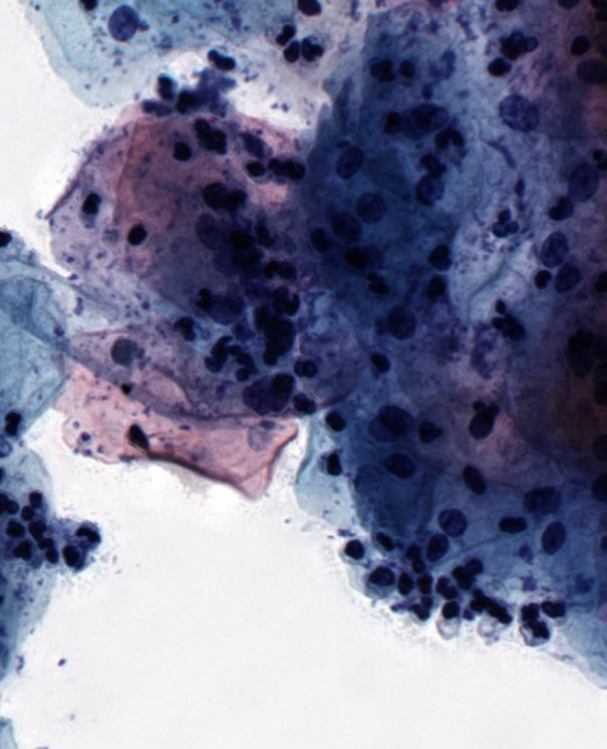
Cervical Pap test under the microscope.
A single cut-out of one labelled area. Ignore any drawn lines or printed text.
Interpretation: intermediate squamous cell(s).